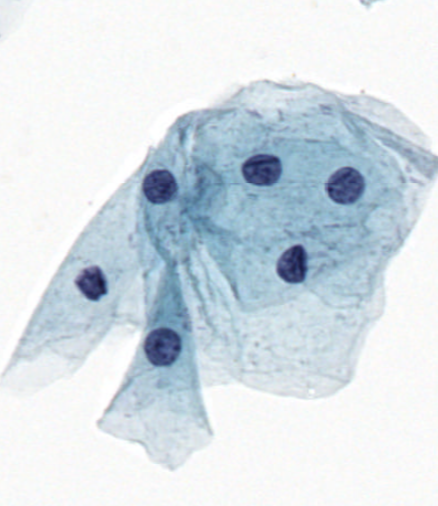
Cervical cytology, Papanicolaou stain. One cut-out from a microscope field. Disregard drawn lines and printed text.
Seen here: intermediate squamous cell(s) (category: normal cellular component).